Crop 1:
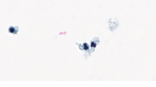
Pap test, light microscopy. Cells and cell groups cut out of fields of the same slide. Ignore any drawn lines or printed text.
Finding: neutrophil(s)
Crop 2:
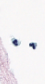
Finding: neutrophil(s)
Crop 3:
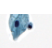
Finding: squamous metaplasia
Category: non-neoplastic finding